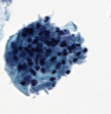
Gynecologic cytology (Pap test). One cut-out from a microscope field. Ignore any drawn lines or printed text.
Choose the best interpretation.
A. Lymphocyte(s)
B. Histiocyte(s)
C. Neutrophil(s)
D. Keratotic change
C. Neutrophil(s)